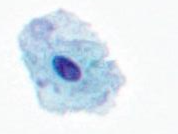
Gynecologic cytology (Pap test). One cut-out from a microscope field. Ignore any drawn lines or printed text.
Finding: shift in flora suggestive of bacterial vaginosis
Category: organism